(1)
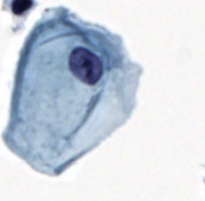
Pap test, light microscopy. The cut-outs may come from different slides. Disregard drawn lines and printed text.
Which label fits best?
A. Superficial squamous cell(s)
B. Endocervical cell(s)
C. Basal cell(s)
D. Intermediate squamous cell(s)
D. Intermediate squamous cell(s)
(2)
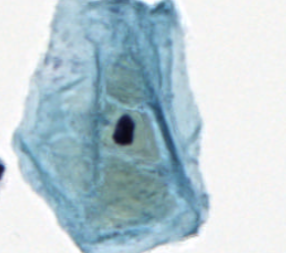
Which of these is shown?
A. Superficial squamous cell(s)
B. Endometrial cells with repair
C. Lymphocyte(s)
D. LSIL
A. Superficial squamous cell(s)
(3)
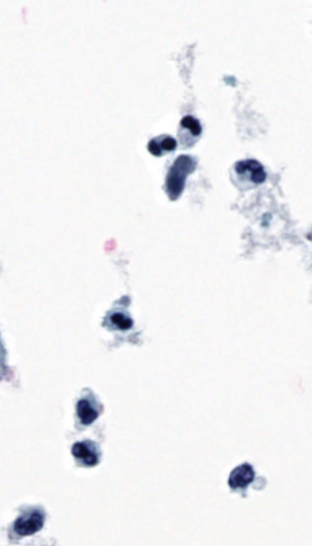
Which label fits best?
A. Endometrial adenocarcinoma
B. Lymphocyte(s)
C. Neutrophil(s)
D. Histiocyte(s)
C. Neutrophil(s)